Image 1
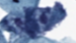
Cervical Pap test under the microscope.
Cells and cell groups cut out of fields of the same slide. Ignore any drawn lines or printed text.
This shows Gardnerella vaginalis (shift in flora suggestive of bacterial vaginosis).
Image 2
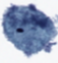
The finding here is Gardnerella vaginalis (shift in flora suggestive of bacterial vaginosis).
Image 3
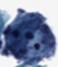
Gardnerella vaginalis (shift in flora suggestive of bacterial vaginosis).
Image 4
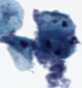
Read as Gardnerella vaginalis (shift in flora suggestive of bacterial vaginosis).
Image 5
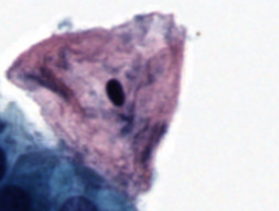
Superficial squamous cell(s). Category: normal cellular component.